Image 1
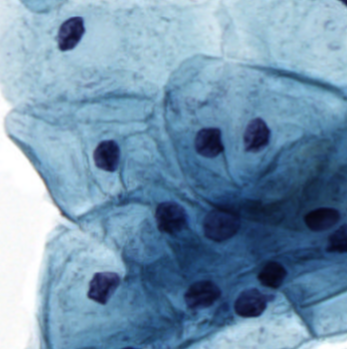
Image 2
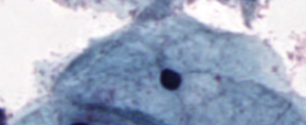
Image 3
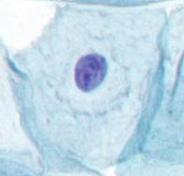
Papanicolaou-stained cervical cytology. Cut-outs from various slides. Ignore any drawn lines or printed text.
Image 1: intermediate squamous cell(s)
Image 2: superficial squamous cell(s)
Image 3: intermediate squamous cell(s)